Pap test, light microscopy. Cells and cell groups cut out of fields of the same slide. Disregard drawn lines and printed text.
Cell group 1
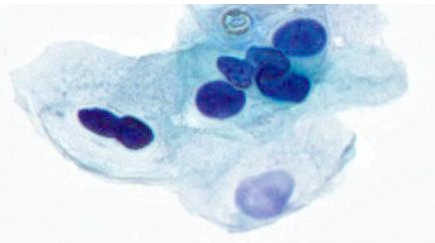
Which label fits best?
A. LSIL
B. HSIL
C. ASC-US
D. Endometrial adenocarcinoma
A. LSIL
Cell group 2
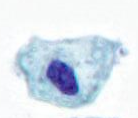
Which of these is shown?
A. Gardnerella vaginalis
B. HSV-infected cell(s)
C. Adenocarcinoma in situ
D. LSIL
D. LSIL
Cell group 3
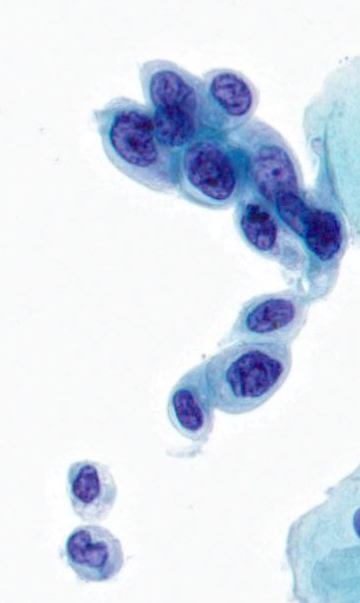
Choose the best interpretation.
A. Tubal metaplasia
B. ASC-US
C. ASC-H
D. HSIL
D. HSIL